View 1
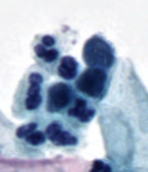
Pap test, light microscopy.
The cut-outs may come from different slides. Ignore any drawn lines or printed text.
This shows neutrophil(s).
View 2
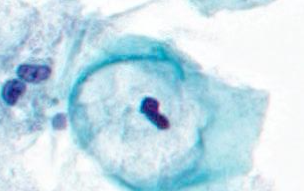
Seen here: ASC-US (category: epithelial cell abnormality, squamous).